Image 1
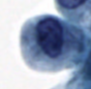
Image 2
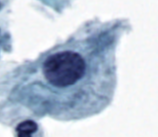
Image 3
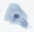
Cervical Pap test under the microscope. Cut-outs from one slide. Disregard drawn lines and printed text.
Image 1: squamous metaplasia
Image 2: squamous cell(s) with repair
Image 3: squamous cell(s) with a perinuclear halo